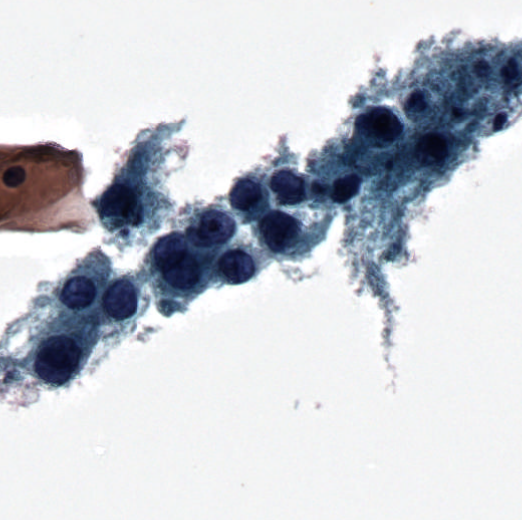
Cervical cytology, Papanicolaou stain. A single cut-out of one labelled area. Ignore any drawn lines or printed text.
Atypical glandular cells, NOS. Category: epithelial cell abnormality, glandular.